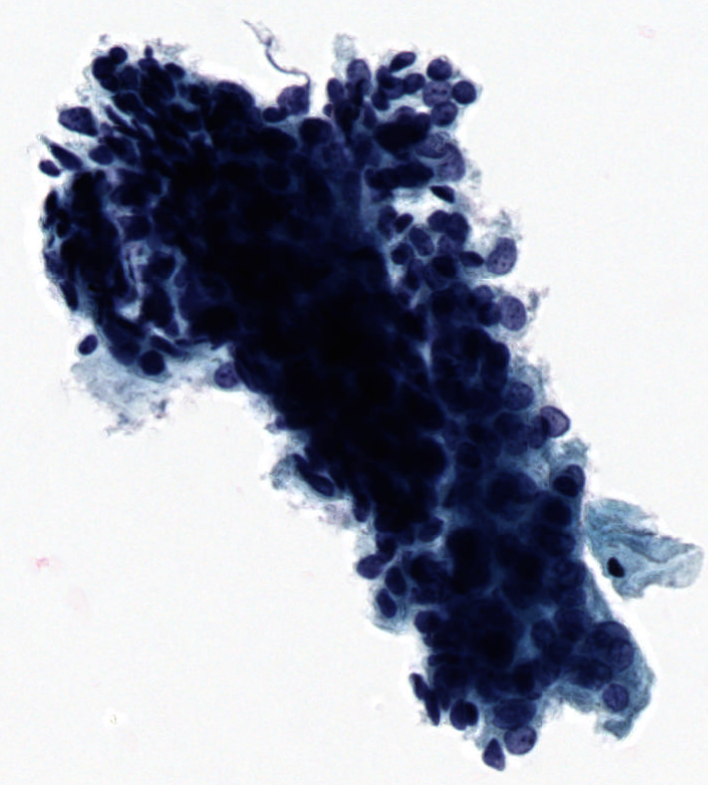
Papanicolaou-stained cervical cytology.
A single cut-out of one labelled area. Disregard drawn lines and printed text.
{"finding": "HSIL", "category": "epithelial cell abnormality, squamous"}